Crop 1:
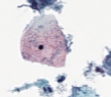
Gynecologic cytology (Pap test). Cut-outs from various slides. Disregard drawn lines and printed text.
Interpretation: superficial squamous cell(s).
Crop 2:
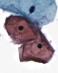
Superficial squamous cell(s). Category: normal cellular component.
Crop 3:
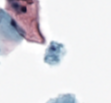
This shows Trichomonas vaginalis.